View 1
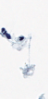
Gynecologic cytology (Pap test).
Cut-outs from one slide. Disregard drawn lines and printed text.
{"finding": "neutrophil(s)"}
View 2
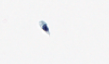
{"finding": "neutrophil(s)"}
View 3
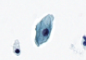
{"finding": "squamous metaplasia", "category": "non-neoplastic finding"}
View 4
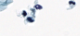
{"finding": "neutrophil(s)"}
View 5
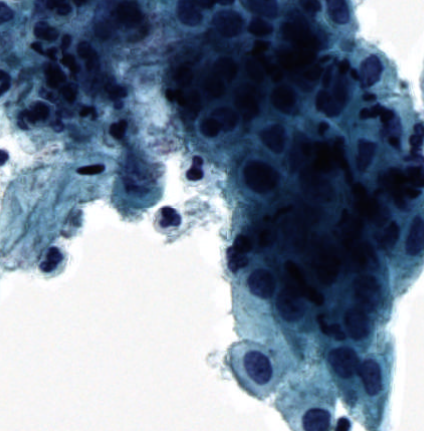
{"finding": "squamous metaplasia", "category": "non-neoplastic finding"}
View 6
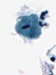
{"finding": "squamous metaplasia", "category": "non-neoplastic finding"}